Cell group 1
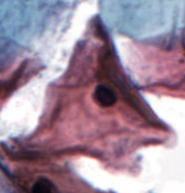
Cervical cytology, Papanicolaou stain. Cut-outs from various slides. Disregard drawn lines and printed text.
Read as superficial squamous cell(s).
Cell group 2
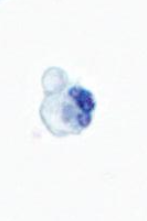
This shows neutrophil(s).
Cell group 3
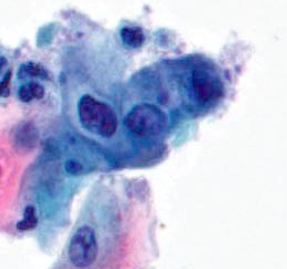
Interpretation: low-grade squamous intraepithelial lesion (LSIL).
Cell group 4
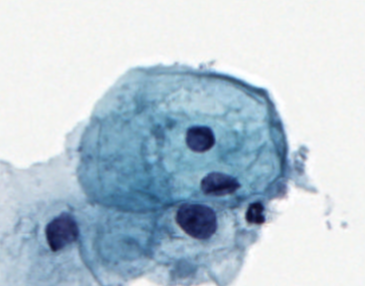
Intermediate squamous cell(s). Category: normal cellular component.